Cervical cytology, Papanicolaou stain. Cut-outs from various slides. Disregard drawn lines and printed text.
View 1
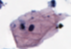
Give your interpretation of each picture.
Superficial squamous cell(s). Category: normal cellular component.
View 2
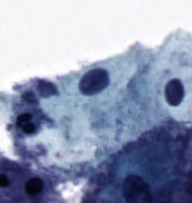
The finding here is intermediate squamous cell(s).
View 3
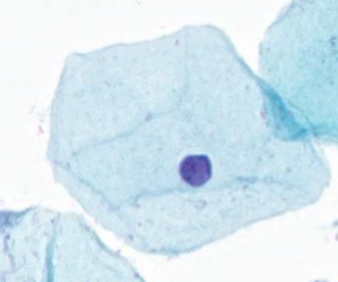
The finding here is intermediate squamous cell(s).
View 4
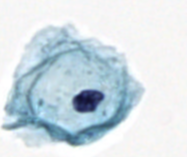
Interpretation: intermediate squamous cell(s).
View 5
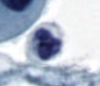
This shows neutrophil(s).